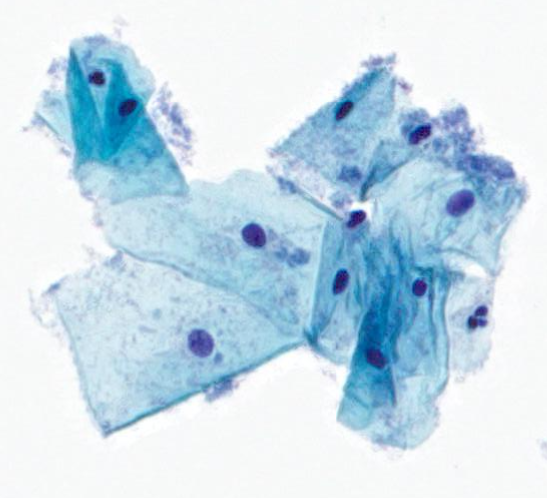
Papanicolaou-stained cervical cytology.
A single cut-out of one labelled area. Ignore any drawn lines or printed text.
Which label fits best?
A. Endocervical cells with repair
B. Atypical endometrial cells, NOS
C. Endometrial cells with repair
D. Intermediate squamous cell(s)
D. Intermediate squamous cell(s)